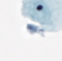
Papanicolaou-stained cervical cytology.
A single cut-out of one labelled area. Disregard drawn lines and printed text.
This shows Trichomonas vaginalis.